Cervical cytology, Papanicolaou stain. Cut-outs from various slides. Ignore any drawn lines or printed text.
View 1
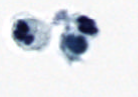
Neutrophil(s).
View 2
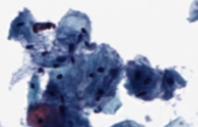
Gardnerella vaginalis. Category: organism.
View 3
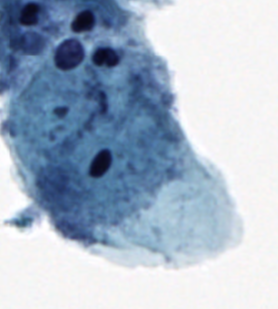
Interpretation: Gardnerella vaginalis.
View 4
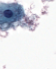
Seen here: squamous metaplasia (category: non-neoplastic finding).
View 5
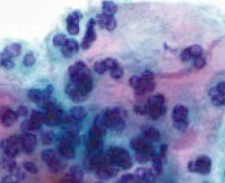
This shows neutrophil(s).